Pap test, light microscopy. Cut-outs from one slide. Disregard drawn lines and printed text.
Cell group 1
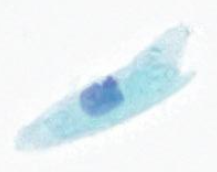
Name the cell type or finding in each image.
Squamous metaplasia. Category: non-neoplastic finding.
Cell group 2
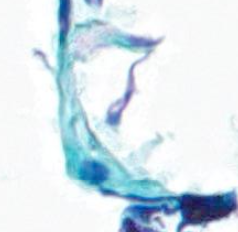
Squamous metaplasia.
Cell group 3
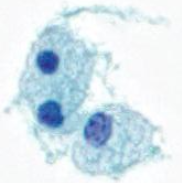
Squamous metaplasia.
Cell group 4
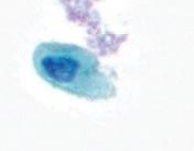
Squamous metaplasia. Category: non-neoplastic finding.
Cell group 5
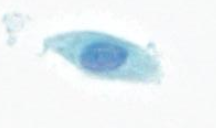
This shows squamous metaplasia.
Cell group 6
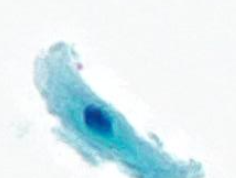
Read as squamous metaplasia.